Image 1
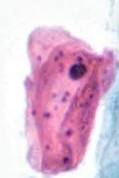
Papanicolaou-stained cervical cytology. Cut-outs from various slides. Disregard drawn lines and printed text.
Seen here: superficial squamous cell(s) (category: normal cellular component).
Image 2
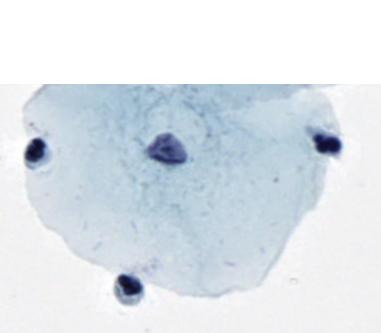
Interpretation: intermediate squamous cell(s).
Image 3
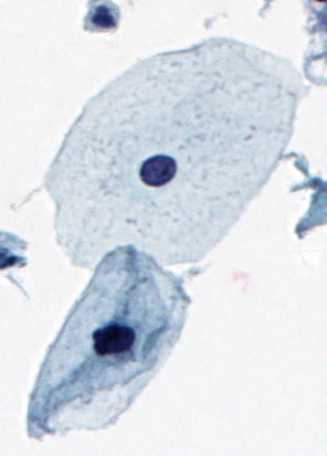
Seen here: intermediate squamous cell(s) (category: normal cellular component).
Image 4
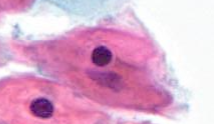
The finding here is superficial squamous cell(s).
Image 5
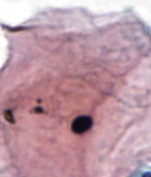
The finding here is superficial squamous cell(s).